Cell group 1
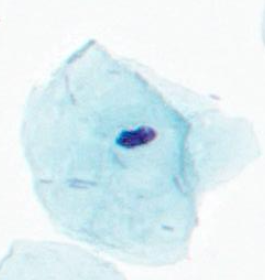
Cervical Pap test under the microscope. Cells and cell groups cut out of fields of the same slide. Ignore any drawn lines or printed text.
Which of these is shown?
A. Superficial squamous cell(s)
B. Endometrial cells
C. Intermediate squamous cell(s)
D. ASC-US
A. Superficial squamous cell(s)
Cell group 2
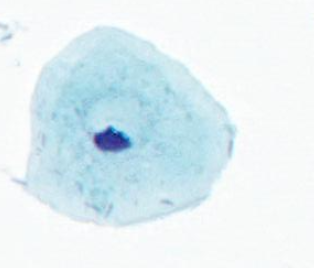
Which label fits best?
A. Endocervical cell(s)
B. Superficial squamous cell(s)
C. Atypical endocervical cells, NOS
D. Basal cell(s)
B. Superficial squamous cell(s)